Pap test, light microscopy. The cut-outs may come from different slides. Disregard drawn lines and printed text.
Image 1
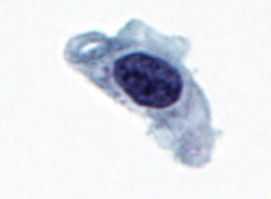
High-grade squamous intraepithelial lesion (HSIL).
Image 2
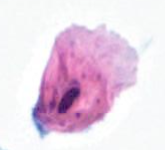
This shows superficial squamous cell(s).
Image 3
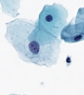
This shows intermediate squamous cell(s).
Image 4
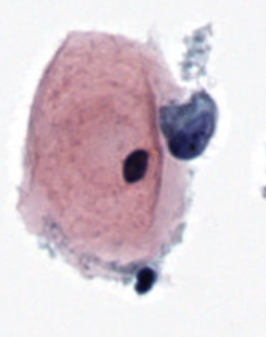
Superficial squamous cell(s). Category: normal cellular component.
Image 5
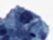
Interpretation: low-grade squamous intraepithelial lesion (LSIL).